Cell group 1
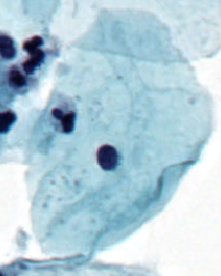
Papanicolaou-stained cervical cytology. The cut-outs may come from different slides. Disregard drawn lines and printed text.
The finding here is superficial squamous cell(s).
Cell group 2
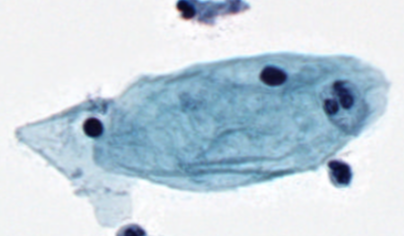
Read as superficial squamous cell(s).
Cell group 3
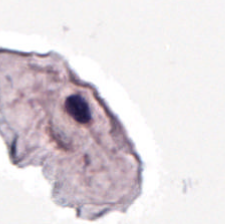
The finding here is superficial squamous cell(s).
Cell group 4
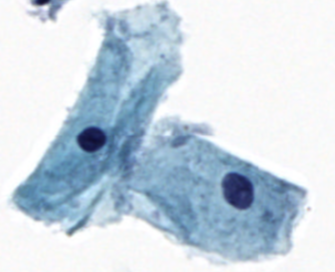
The finding here is superficial squamous cell(s).
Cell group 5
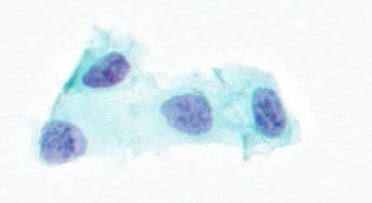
This shows LSIL.